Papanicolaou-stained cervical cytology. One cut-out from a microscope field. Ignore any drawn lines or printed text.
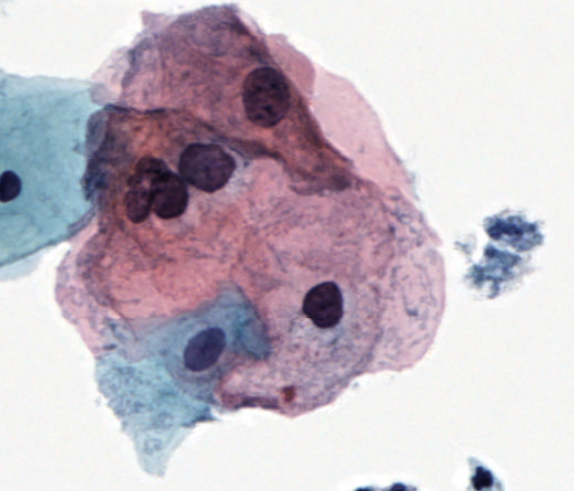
Read as atypical squamous cells of undetermined significance (ASC-US).